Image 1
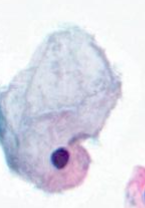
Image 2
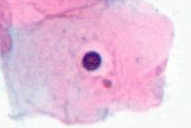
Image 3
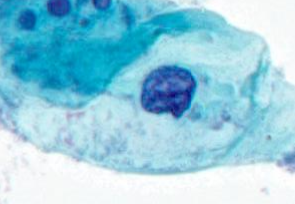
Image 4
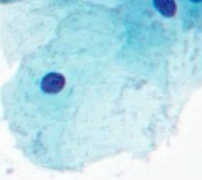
Gynecologic cytology (Pap test).
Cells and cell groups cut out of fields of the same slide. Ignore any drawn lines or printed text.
Image 1: superficial squamous cell(s)
Image 2: superficial squamous cell(s)
Image 3: low-grade squamous intraepithelial lesion (LSIL)
Image 4: intermediate squamous cell(s)